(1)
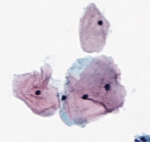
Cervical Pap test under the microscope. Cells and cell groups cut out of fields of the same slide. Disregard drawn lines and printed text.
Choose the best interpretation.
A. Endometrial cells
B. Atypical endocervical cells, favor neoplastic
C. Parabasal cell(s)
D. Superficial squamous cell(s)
D. Superficial squamous cell(s)
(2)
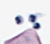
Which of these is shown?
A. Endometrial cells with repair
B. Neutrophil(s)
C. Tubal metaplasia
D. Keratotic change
B. Neutrophil(s)
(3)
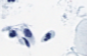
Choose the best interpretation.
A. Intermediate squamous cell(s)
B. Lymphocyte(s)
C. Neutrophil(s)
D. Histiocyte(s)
C. Neutrophil(s)